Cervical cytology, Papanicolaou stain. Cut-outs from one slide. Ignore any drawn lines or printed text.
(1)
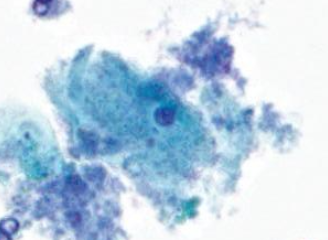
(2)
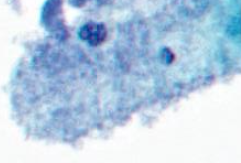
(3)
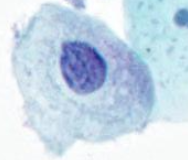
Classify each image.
Image 1: shift in flora suggestive of bacterial vaginosis
Image 2: shift in flora suggestive of bacterial vaginosis
Image 3: low-grade squamous intraepithelial lesion (LSIL)